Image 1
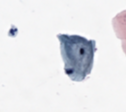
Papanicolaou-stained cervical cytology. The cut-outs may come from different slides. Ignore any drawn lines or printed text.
Read as shift in flora suggestive of bacterial vaginosis.
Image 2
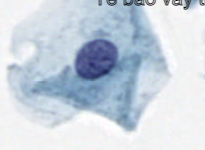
Intermediate squamous cell(s). Category: normal cellular component.
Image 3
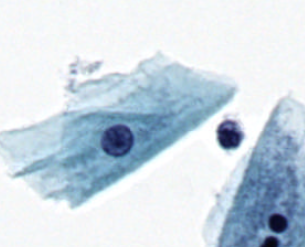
The finding here is intermediate squamous cell(s).
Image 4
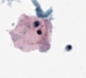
Superficial squamous cell(s).